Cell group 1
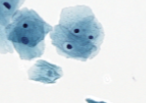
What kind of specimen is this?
Gynecologic cytology (Pap test).
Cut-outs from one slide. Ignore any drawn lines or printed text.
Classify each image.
Interpretation: superficial squamous cell(s).
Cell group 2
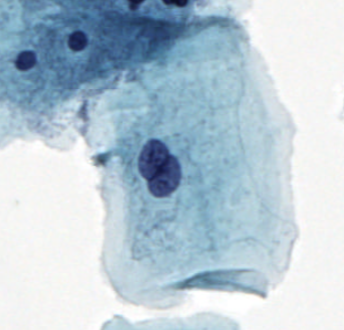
Seen here: intermediate squamous cell(s) (category: normal cellular component).
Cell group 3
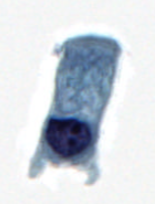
Interpretation: endocervical glandular cell(s).
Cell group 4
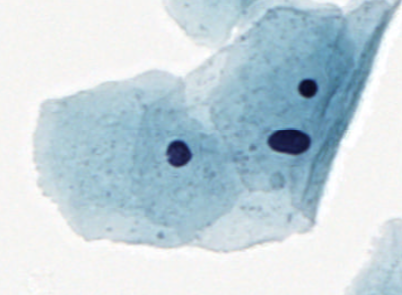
The finding here is intermediate squamous cell(s).
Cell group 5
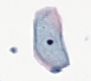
Read as superficial squamous cell(s).